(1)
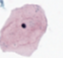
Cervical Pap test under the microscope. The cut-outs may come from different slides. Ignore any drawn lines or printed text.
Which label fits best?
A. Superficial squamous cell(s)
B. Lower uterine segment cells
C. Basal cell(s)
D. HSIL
A. Superficial squamous cell(s)
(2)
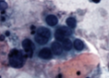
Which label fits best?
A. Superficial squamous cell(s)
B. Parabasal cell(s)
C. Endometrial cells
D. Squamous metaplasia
C. Endometrial cells
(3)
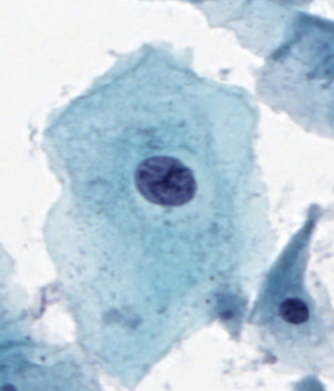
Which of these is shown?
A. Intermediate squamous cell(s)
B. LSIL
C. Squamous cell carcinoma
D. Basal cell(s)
A. Intermediate squamous cell(s)